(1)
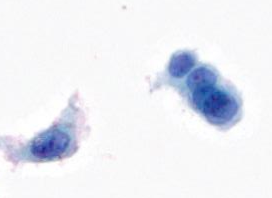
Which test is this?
Cervical cytology, Papanicolaou stain.
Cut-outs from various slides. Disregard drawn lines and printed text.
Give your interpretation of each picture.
Interpretation: HSIL.
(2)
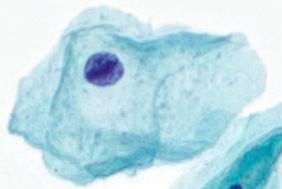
The finding here is intermediate squamous cell(s).
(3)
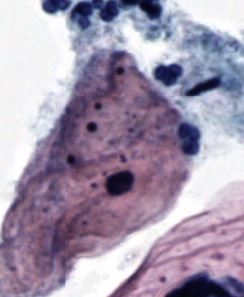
Read as superficial squamous cell(s).
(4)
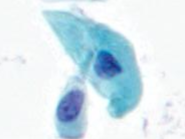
The finding here is squamous metaplasia.